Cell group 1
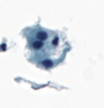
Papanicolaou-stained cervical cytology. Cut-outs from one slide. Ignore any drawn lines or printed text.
{"finding": "intermediate squamous cell(s)", "category": "normal cellular component"}
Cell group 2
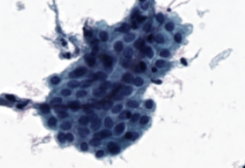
{"finding": "parabasal cell(s)", "category": "normal cellular component"}
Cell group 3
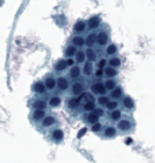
{"finding": "parabasal cell(s)", "category": "normal cellular component"}